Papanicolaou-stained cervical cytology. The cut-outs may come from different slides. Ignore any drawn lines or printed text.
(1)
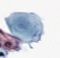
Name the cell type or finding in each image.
Intermediate squamous cell(s). Category: normal cellular component.
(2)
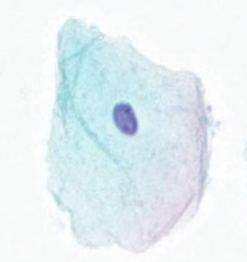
Intermediate squamous cell(s).
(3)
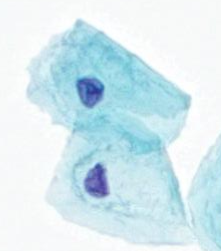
Interpretation: intermediate squamous cell(s).
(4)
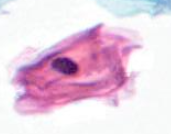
Interpretation: superficial squamous cell(s).
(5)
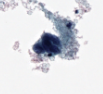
Atypical glandular cells, not otherwise specified (AGC-NOS).
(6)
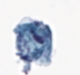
Shift in flora suggestive of bacterial vaginosis.
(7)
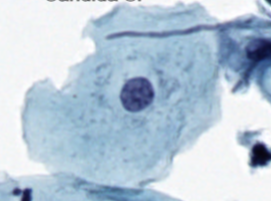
Read as intermediate squamous cell(s).
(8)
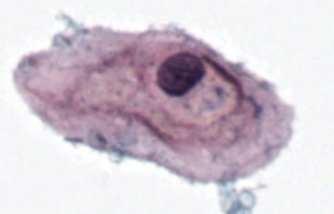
Atypical squamous cells of undetermined significance (ASC-US).